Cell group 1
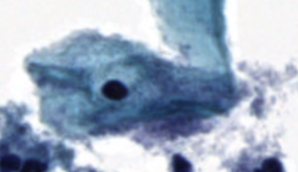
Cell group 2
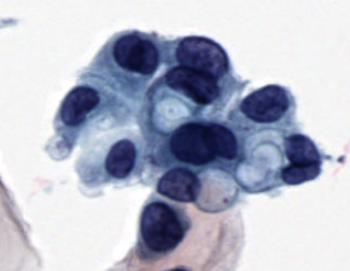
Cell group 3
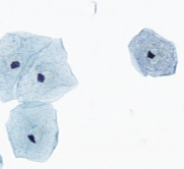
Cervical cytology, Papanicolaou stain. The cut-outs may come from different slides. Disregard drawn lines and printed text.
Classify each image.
Cell group 1: shift in flora suggestive of bacterial vaginosis
Cell group 2: high-grade squamous intraepithelial lesion (HSIL)
Cell group 3: superficial squamous cell(s)